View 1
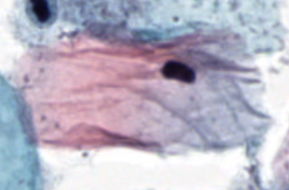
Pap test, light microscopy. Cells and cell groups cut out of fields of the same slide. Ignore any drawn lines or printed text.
Finding: superficial squamous cell(s)
Category: normal cellular component
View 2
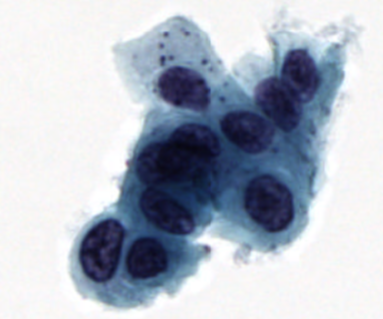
Finding: high-grade squamous intraepithelial lesion (HSIL)
Category: epithelial cell abnormality, squamous
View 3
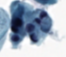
Finding: endocervical cell(s)
Category: normal cellular component
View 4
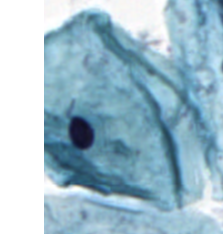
Finding: superficial squamous cell(s)
Category: normal cellular component
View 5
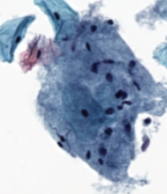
Finding: Gardnerella vaginalis
Category: organism
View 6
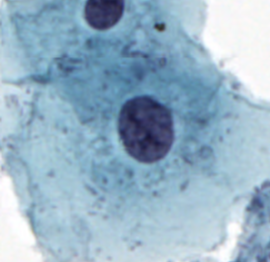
Finding: LSIL
Category: epithelial cell abnormality, squamous